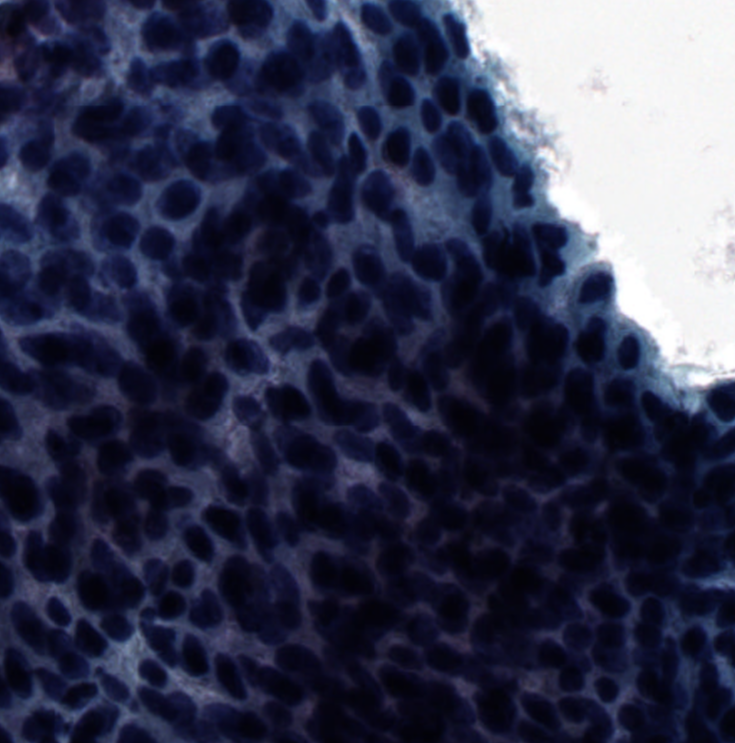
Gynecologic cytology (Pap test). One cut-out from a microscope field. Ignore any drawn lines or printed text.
The finding here is basal cell(s).